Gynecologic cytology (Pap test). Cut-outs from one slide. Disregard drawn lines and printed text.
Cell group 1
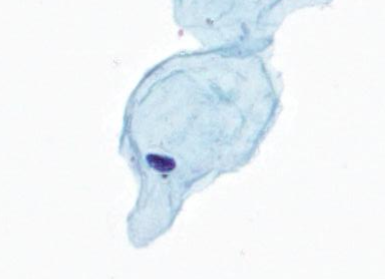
{"finding": "superficial squamous cell(s)", "category": "normal cellular component"}
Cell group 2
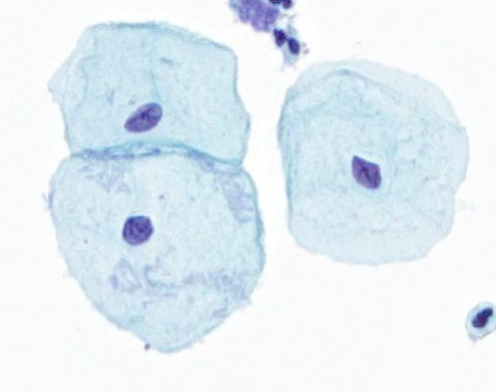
{"finding": "intermediate squamous cell(s)", "category": "normal cellular component"}
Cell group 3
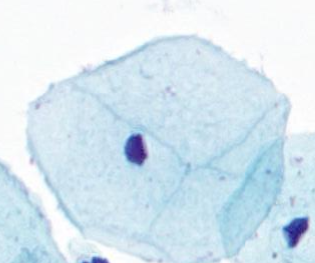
{"finding": "intermediate squamous cell(s)", "category": "normal cellular component"}